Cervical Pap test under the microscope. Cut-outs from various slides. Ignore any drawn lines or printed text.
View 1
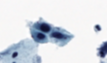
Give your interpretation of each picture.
Seen here: atypical squamous cells, cannot exclude HSIL (ASC-H) (category: epithelial cell abnormality, squamous).
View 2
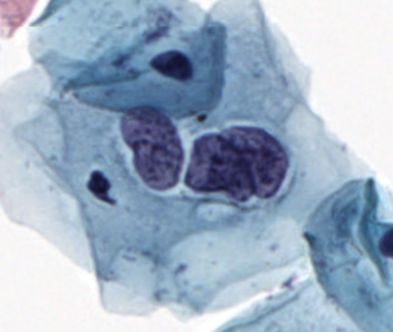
The finding here is LSIL.
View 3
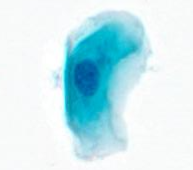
Intermediate squamous cell(s).
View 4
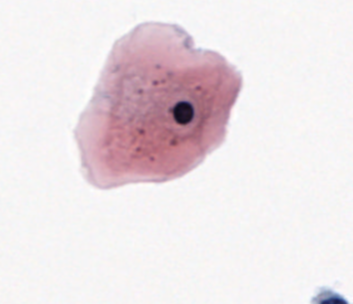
Interpretation: superficial squamous cell(s).
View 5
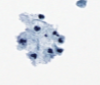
The finding here is polymorphonuclear neutrophil(s).
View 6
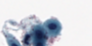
Seen here: basal cell(s) (category: normal cellular component).